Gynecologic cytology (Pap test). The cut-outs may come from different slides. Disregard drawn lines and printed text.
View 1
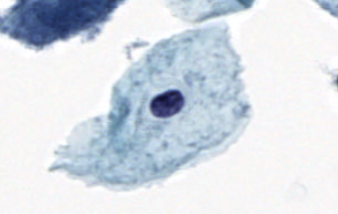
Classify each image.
Seen here: intermediate squamous cell(s) (category: normal cellular component).
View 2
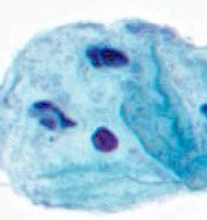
Interpretation: superficial squamous cell(s).
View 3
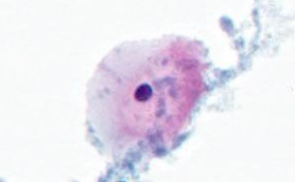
The finding here is superficial squamous cell(s).